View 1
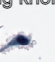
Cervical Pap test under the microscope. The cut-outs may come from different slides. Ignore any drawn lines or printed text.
Finding: atypical glandular cells, NOS
Category: epithelial cell abnormality, glandular
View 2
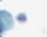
Finding: Trichomonas vaginalis
Category: organism
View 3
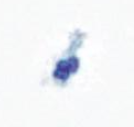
Finding: polymorphonuclear neutrophil(s)
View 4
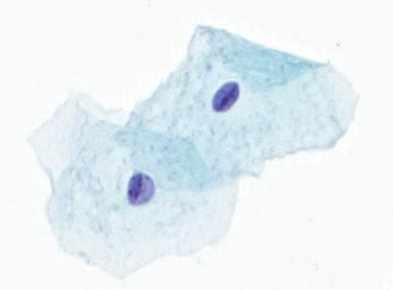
Finding: intermediate squamous cell(s)
Category: normal cellular component